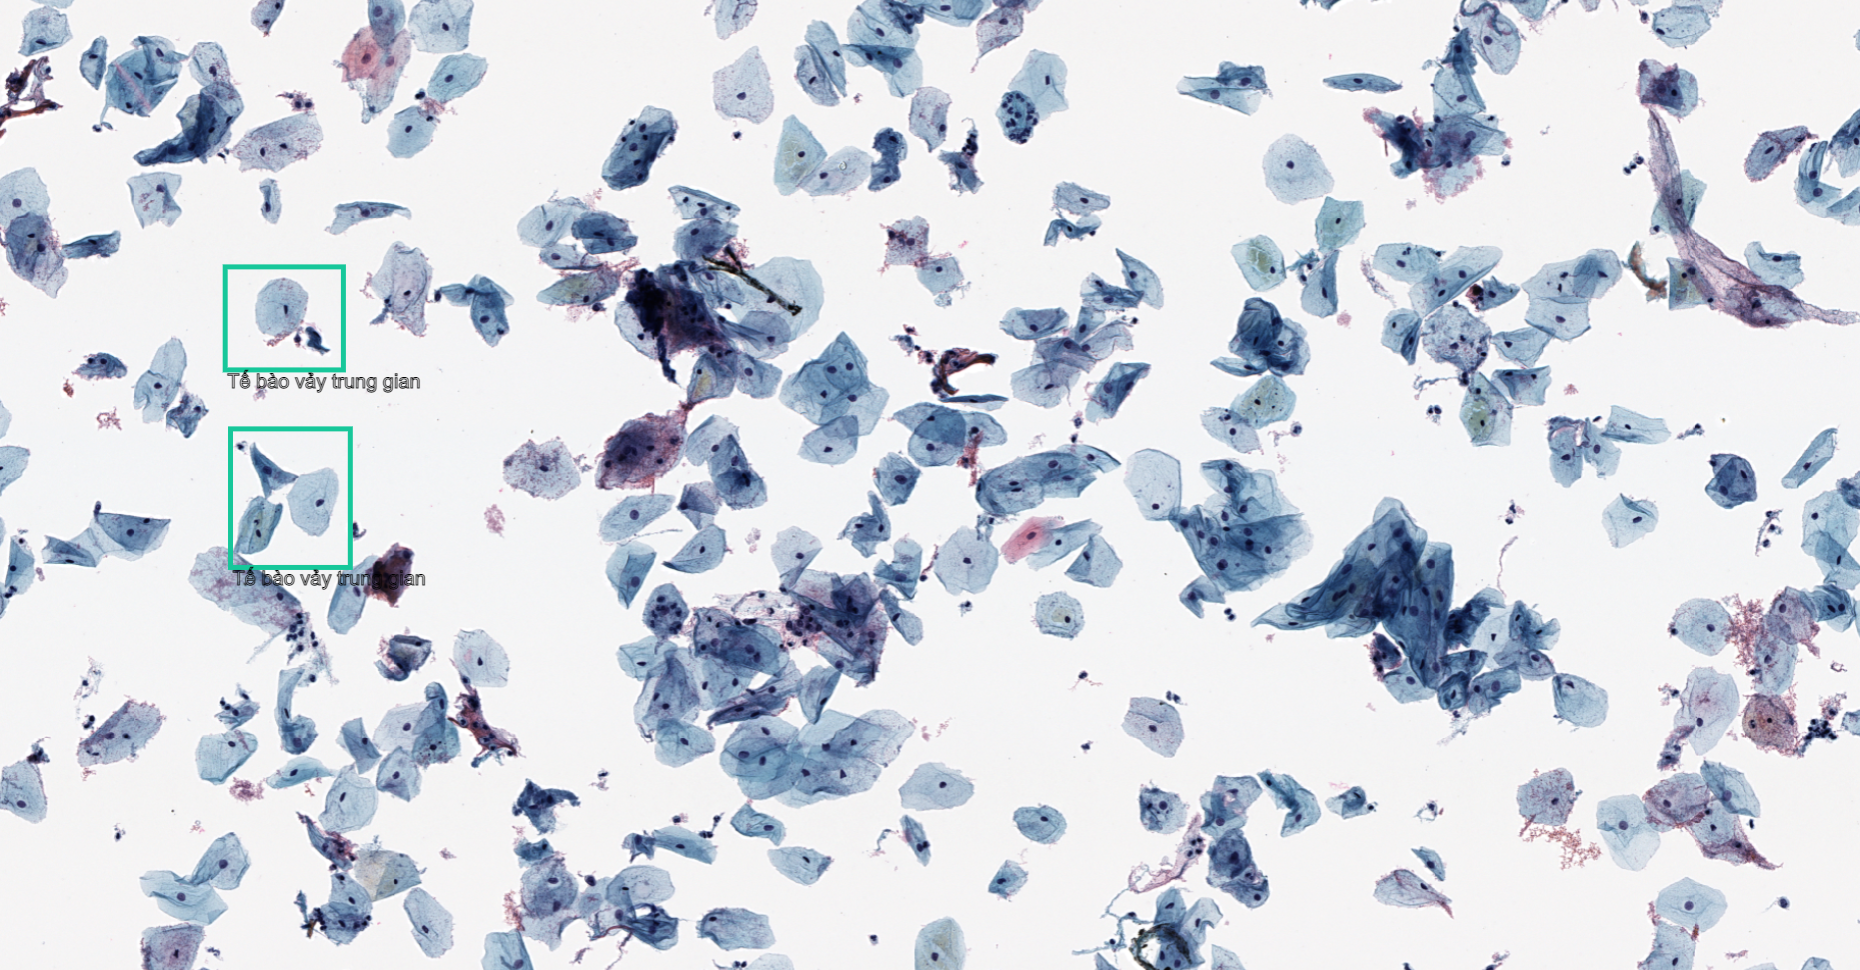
Pap test, light microscopy.
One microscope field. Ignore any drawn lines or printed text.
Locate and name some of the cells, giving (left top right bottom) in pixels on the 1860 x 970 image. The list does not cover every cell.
- (225 267 343 370): intermediate squamous cell(s)
- (231 429 350 567): intermediate squamous cell(s)
- (385 94 441 172): intermediate squamous cell(s)
- (485 419 593 515): intermediate squamous cell(s)
- (698 35 795 129): intermediate squamous cell(s)
- (770 324 896 478): intermediate squamous cell(s)
- (871 198 981 309): intermediate squamous cell(s)
- (892 749 978 827): intermediate squamous cell(s)
- (929 504 1008 614): intermediate squamous cell(s)
- (1026 580 1098 653): intermediate squamous cell(s)
- (1040 169 1143 254): intermediate squamous cell(s)
- (1111 680 1209 772): intermediate squamous cell(s)
- (1114 439 1213 540): intermediate squamous cell(s)
- (1250 117 1340 221): intermediate squamous cell(s)
- (1543 653 1631 746): intermediate squamous cell(s)